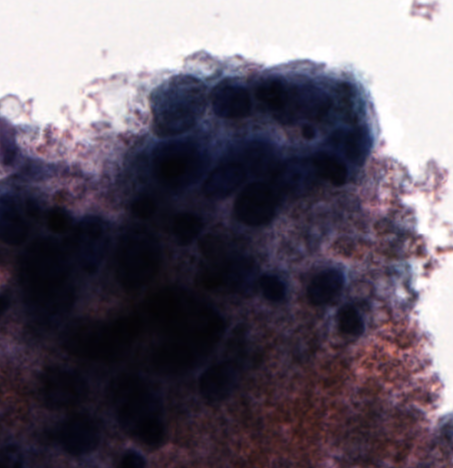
Cervical cytology, Papanicolaou stain.
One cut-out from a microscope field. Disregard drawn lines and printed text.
This shows squamous cell carcinoma.